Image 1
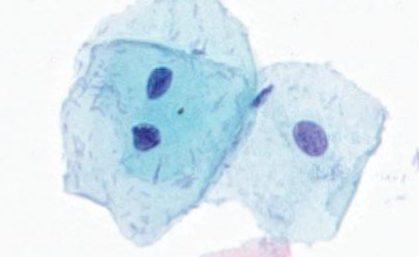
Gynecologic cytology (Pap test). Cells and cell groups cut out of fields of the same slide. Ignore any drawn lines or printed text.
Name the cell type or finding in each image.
This shows intermediate squamous cell(s).
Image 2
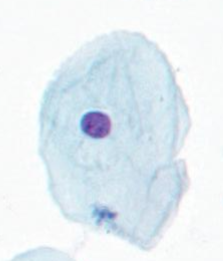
Read as intermediate squamous cell(s).
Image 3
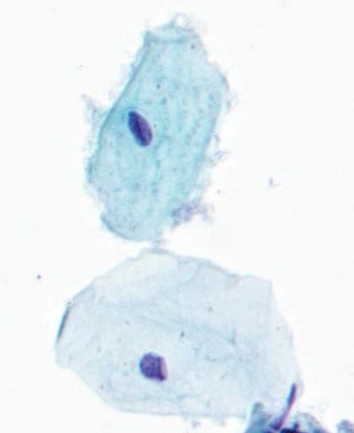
Intermediate squamous cell(s).
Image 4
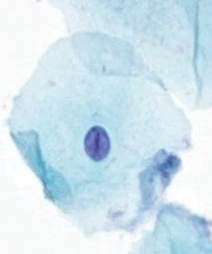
Read as intermediate squamous cell(s).
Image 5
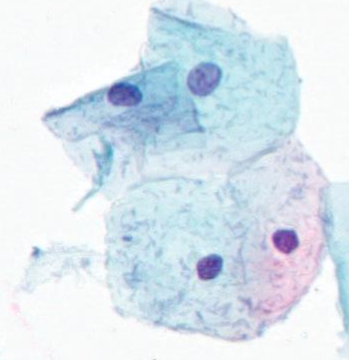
This shows intermediate squamous cell(s).
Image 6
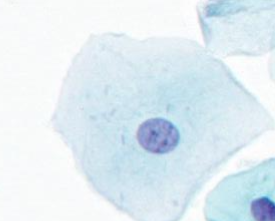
Read as intermediate squamous cell(s).